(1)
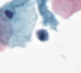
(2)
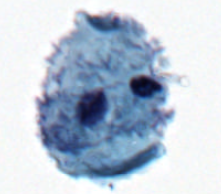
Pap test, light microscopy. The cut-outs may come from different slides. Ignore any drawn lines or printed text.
Image 1: Trichomonas vaginalis
Image 2: shift in flora suggestive of bacterial vaginosis